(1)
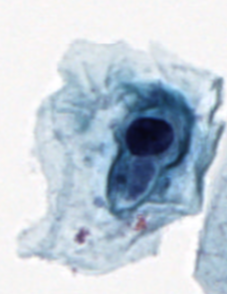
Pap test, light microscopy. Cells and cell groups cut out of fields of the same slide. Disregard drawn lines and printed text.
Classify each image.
Read as low-grade squamous intraepithelial lesion (LSIL).
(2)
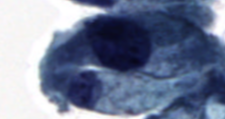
Seen here: ASC-US (category: epithelial cell abnormality, squamous).
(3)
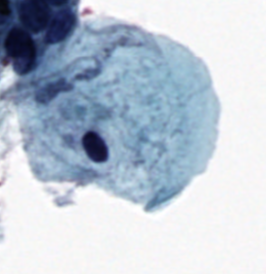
Seen here: superficial squamous cell(s) (category: normal cellular component).
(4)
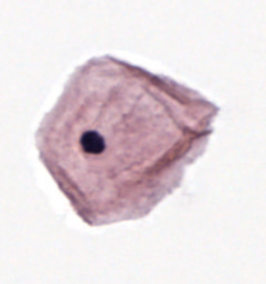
Read as superficial squamous cell(s).
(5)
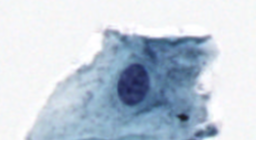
Intermediate squamous cell(s).